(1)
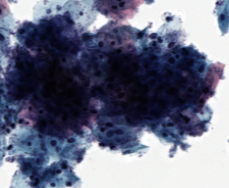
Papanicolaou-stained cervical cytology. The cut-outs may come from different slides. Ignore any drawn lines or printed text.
{"finding": "Gardnerella vaginalis", "category": "organism"}
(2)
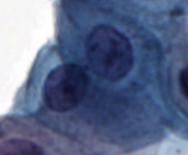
{"finding": "ASC-US", "category": "epithelial cell abnormality, squamous"}
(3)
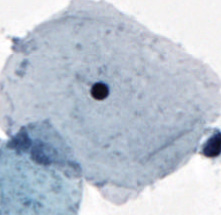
{"finding": "superficial squamous cell(s)", "category": "normal cellular component"}